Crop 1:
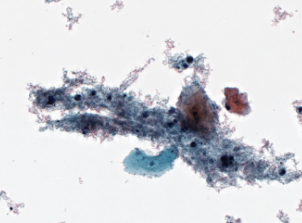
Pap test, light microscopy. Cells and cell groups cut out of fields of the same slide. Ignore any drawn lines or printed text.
The finding here is Candida spp.
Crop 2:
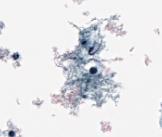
Candida spp.
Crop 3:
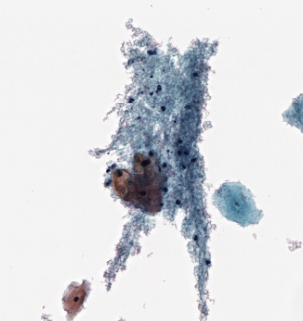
Candida spp. Category: organism.
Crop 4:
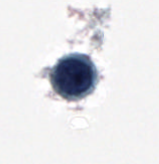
Atypical glandular cells, not otherwise specified (AGC-NOS).
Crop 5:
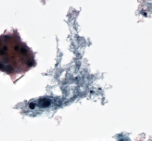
This shows Candida spp.